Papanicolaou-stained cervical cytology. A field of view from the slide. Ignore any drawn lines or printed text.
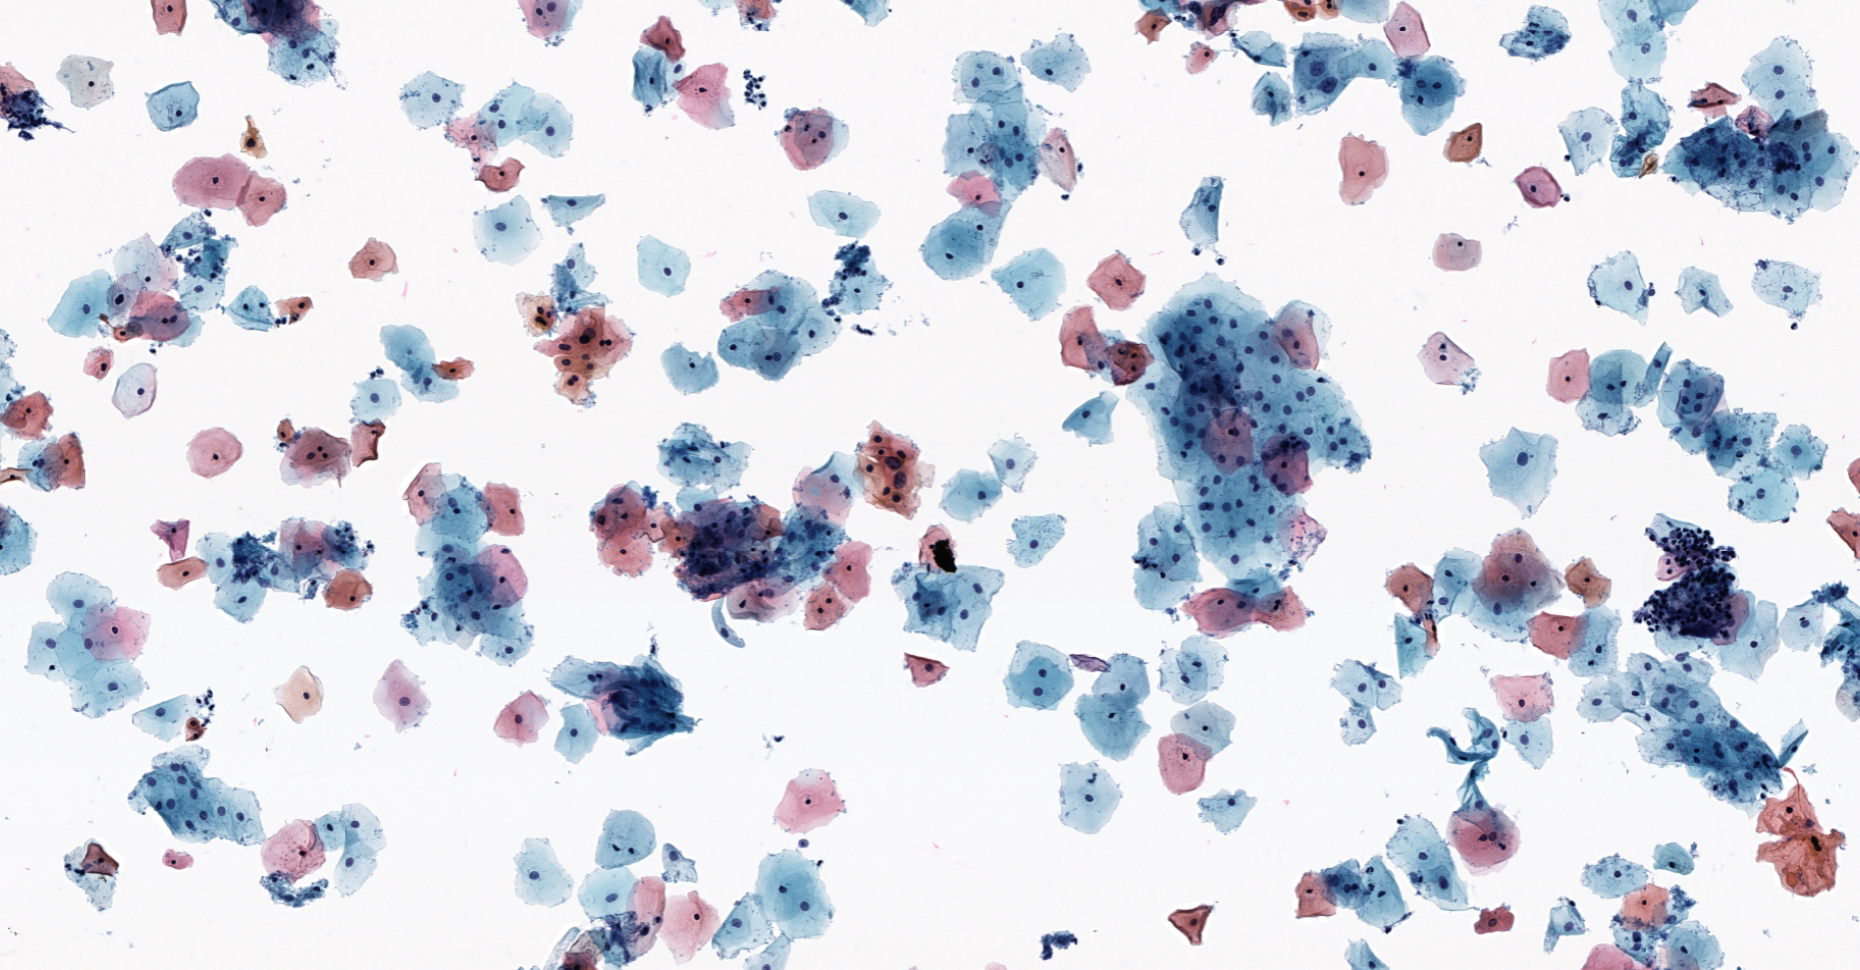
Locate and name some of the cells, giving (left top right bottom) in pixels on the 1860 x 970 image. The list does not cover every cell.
- (839 407 948 530): LSIL